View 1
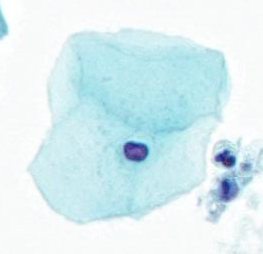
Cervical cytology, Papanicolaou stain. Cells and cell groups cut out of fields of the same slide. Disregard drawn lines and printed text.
Superficial squamous cell(s).
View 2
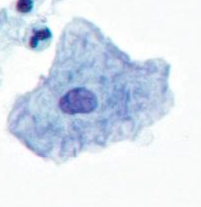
Read as Gardnerella vaginalis (shift in flora suggestive of bacterial vaginosis).
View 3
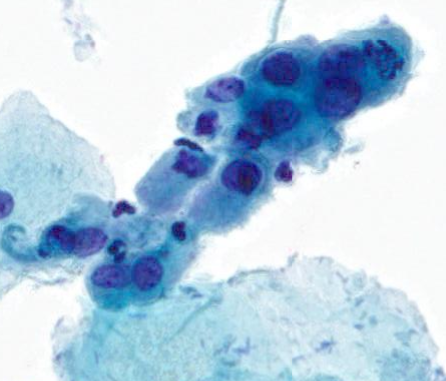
This shows endocervical glandular cell(s).
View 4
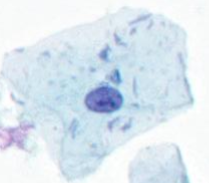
Seen here: intermediate squamous cell(s) (category: normal cellular component).
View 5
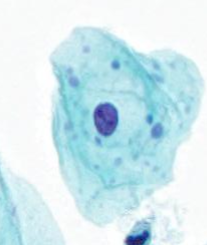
Read as intermediate squamous cell(s).